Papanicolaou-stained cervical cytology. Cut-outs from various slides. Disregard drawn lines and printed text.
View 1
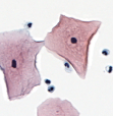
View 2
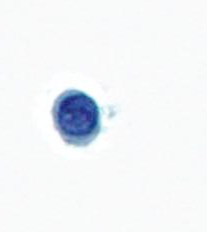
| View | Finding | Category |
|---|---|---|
| 1 | superficial squamous cell(s) | normal cellular component |
| 2 | atypical squamous cells, cannot exclude HSIL (ASC-H) | epithelial cell abnormality, squamous |